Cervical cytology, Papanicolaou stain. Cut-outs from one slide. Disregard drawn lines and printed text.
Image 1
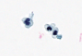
{"finding": "neutrophil(s)"}
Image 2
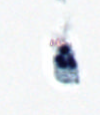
{"finding": "neutrophil(s)"}
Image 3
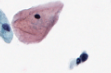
{"finding": "keratotic change", "category": "non-neoplastic finding"}
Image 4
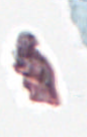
{"finding": "keratotic change", "category": "non-neoplastic finding"}
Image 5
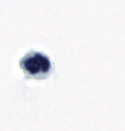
{"finding": "neutrophil(s)"}